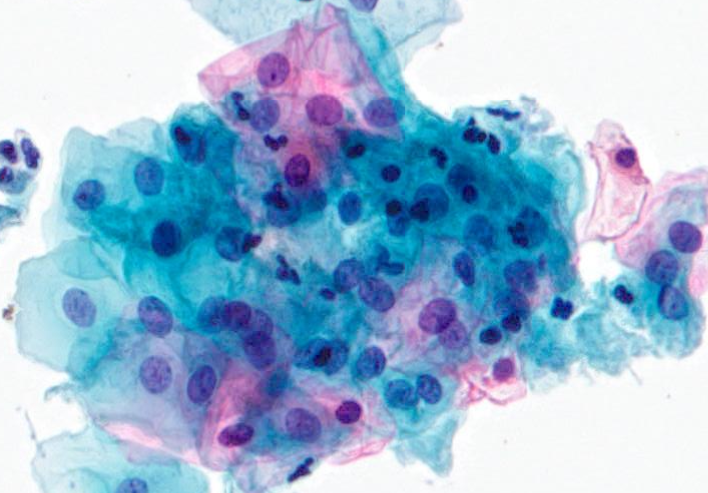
Cervical cytology, Papanicolaou stain.
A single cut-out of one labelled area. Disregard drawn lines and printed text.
Seen here: atypical squamous cells of undetermined significance (ASC-US) (category: epithelial cell abnormality, squamous).